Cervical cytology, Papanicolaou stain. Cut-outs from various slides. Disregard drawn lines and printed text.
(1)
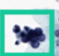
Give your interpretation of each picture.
HSIL. Category: epithelial cell abnormality, squamous.
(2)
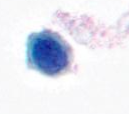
HSIL.
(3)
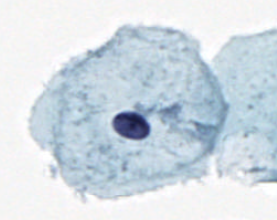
Read as intermediate squamous cell(s).
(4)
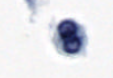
The finding here is neutrophil(s).
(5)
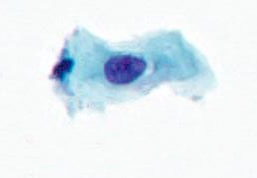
Seen here: ASC-US (category: epithelial cell abnormality, squamous).
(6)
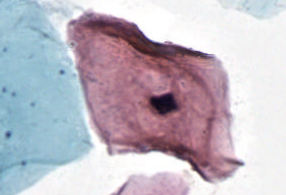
Seen here: superficial squamous cell(s) (category: normal cellular component).